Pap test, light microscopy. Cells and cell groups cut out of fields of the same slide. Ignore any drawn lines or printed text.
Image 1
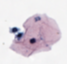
Interpretation: superficial squamous cell(s).
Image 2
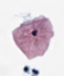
Read as superficial squamous cell(s).
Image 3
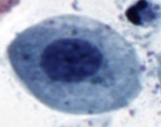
Read as parabasal cell(s).
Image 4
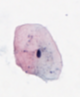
Read as superficial squamous cell(s).
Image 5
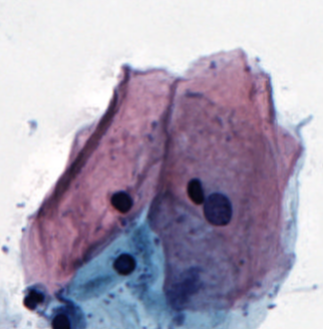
Superficial squamous cell(s). Category: normal cellular component.
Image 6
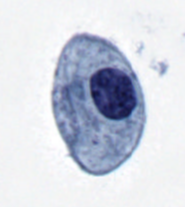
The finding here is ASC-US.
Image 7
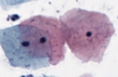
Interpretation: superficial squamous cell(s).
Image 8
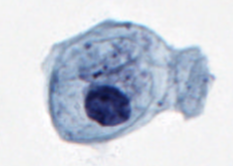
The finding here is ASC-US.